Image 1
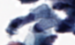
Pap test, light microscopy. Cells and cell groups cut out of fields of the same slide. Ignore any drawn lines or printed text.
{"finding": "endocervical cell(s)", "category": "normal cellular component"}
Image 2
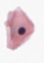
{"finding": "keratotic change", "category": "non-neoplastic finding"}